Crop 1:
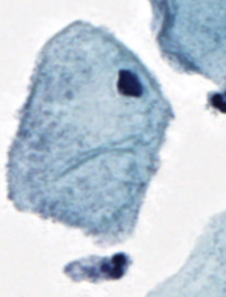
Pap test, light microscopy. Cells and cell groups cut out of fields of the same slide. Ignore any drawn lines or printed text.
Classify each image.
Seen here: superficial squamous cell(s) (category: normal cellular component).
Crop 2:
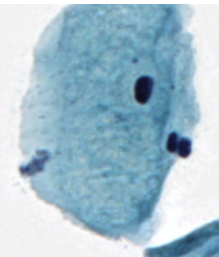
The finding here is superficial squamous cell(s).